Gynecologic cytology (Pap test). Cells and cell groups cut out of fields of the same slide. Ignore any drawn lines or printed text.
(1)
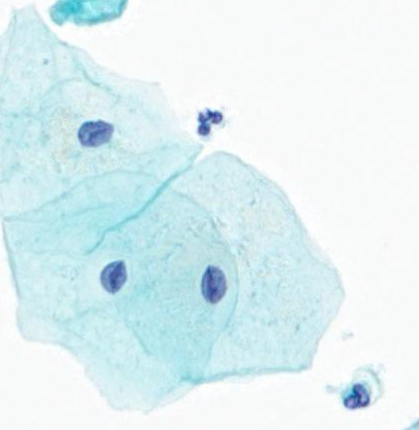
Intermediate squamous cell(s). Category: normal cellular component.
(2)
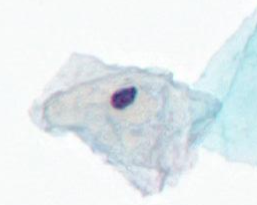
Seen here: superficial squamous cell(s) (category: normal cellular component).
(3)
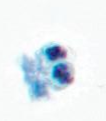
Read as neutrophil(s).
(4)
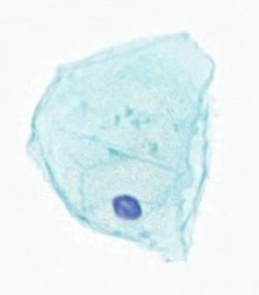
Intermediate squamous cell(s). Category: normal cellular component.
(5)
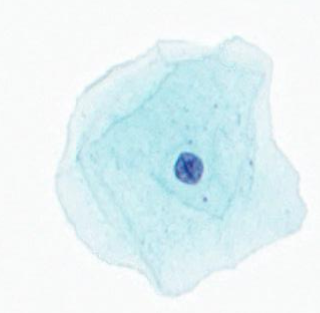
Intermediate squamous cell(s).